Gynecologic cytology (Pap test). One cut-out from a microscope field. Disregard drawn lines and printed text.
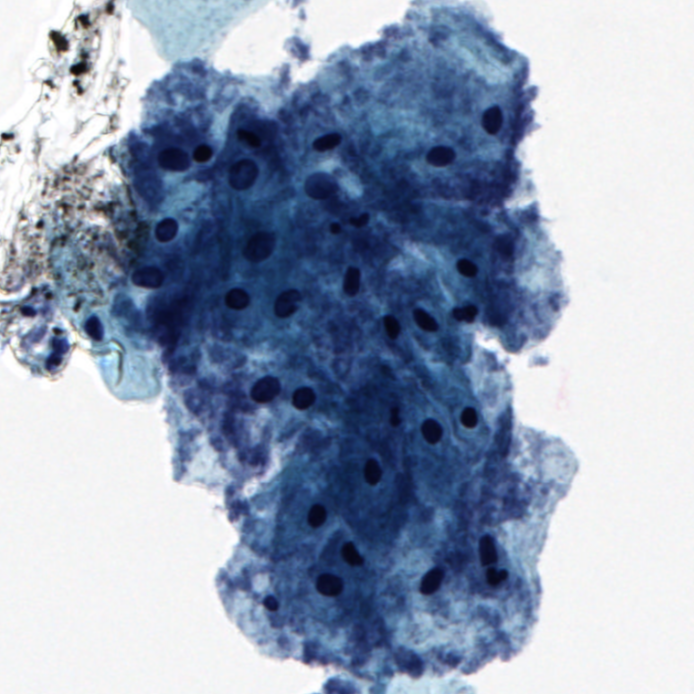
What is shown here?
The finding here is shift in flora suggestive of bacterial vaginosis.